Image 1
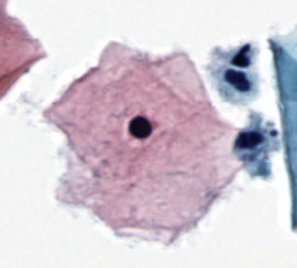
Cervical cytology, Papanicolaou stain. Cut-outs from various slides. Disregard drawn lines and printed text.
Read as superficial squamous cell(s).
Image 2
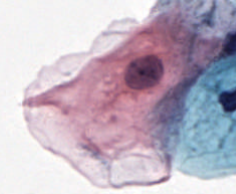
Interpretation: intermediate squamous cell(s).
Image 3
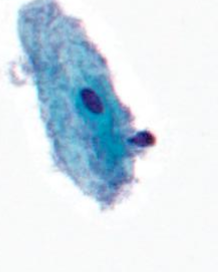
Seen here: Gardnerella vaginalis (shift in flora suggestive of bacterial vaginosis) (category: organism).
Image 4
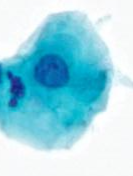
Intermediate squamous cell(s).
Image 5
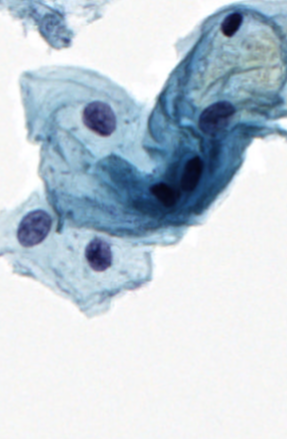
Interpretation: intermediate squamous cell(s).
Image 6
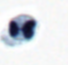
This shows neutrophil(s).
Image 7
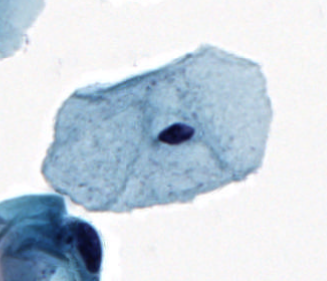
Read as intermediate squamous cell(s).
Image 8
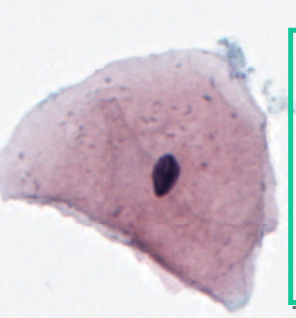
The finding here is superficial squamous cell(s).